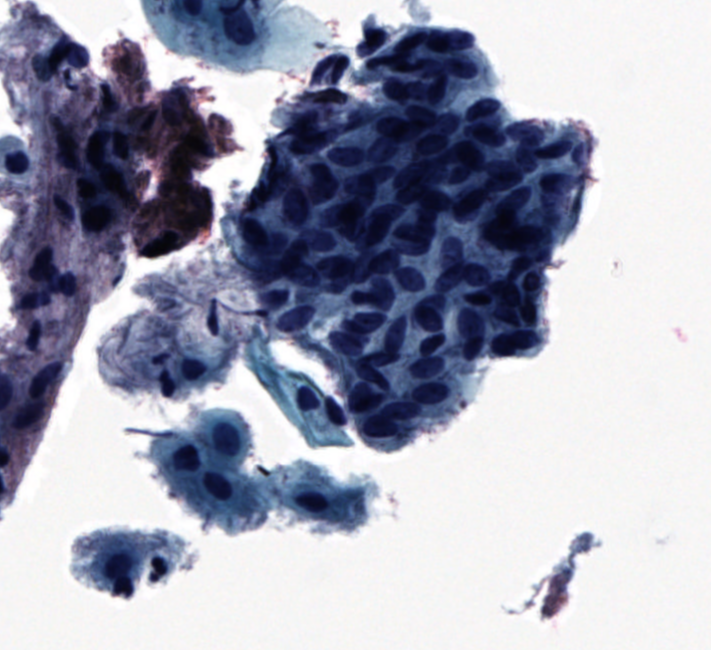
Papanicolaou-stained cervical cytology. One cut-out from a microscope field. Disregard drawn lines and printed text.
{"finding": "squamous metaplasia", "category": "non-neoplastic finding"}